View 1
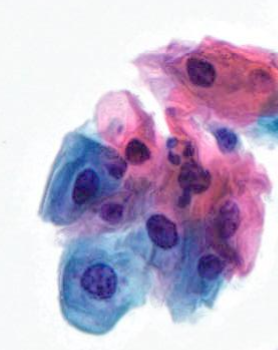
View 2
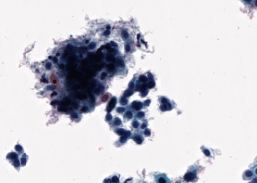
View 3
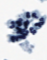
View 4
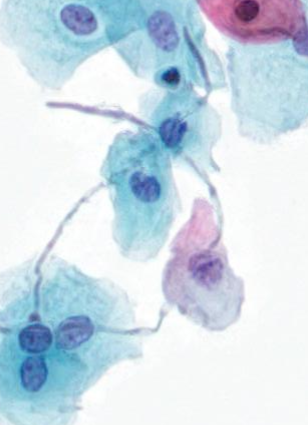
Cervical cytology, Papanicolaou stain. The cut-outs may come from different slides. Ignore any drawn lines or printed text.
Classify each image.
View 1: LSIL
View 2: squamous cell carcinoma
View 3: neutrophil(s)
View 4: Candida spp.